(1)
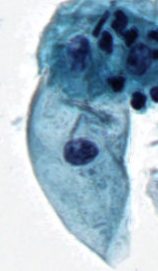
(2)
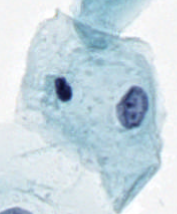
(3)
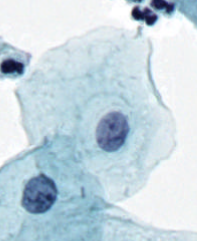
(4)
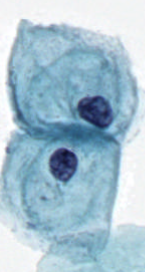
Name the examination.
Cervical cytology, Papanicolaou stain.
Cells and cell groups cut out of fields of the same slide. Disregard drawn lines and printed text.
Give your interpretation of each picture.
Image 1: intermediate squamous cell(s)
Image 2: intermediate squamous cell(s)
Image 3: intermediate squamous cell(s)
Image 4: intermediate squamous cell(s)